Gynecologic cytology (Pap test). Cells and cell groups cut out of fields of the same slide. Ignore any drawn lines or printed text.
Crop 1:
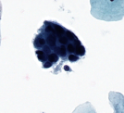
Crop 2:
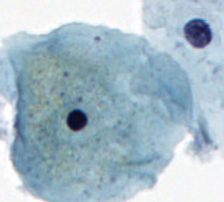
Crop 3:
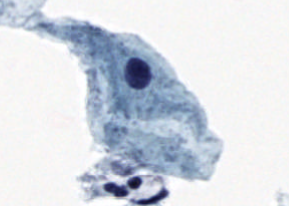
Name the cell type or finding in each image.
Crop 1: HSIL
Crop 2: superficial squamous cell(s)
Crop 3: intermediate squamous cell(s)